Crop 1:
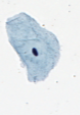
Cervical Pap test under the microscope.
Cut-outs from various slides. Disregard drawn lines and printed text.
Superficial squamous cell(s).
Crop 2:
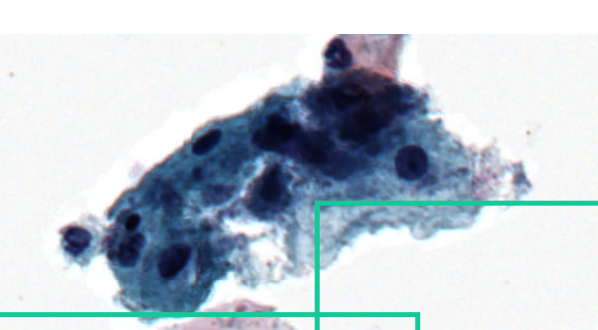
Read as squamous metaplasia.
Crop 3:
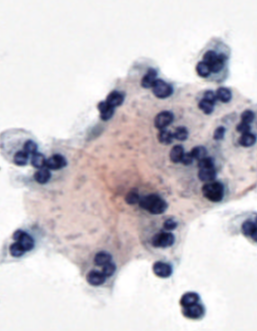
The finding here is superficial squamous cell(s).
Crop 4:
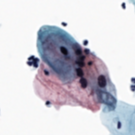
ASC-US.
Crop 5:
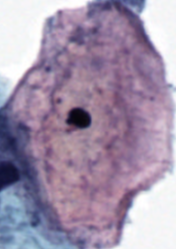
This shows superficial squamous cell(s).